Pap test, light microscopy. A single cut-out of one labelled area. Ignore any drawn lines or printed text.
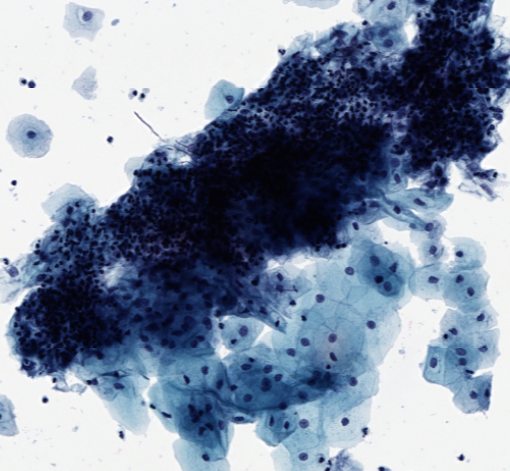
Read as Candida spp.